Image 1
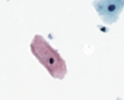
Cervical Pap test under the microscope.
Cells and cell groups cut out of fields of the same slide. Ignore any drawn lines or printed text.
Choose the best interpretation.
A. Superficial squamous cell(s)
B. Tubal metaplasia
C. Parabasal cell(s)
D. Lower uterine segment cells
A. Superficial squamous cell(s)
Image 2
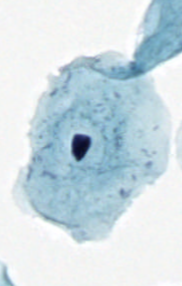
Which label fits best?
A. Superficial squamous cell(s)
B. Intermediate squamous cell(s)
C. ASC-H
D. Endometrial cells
B. Intermediate squamous cell(s)